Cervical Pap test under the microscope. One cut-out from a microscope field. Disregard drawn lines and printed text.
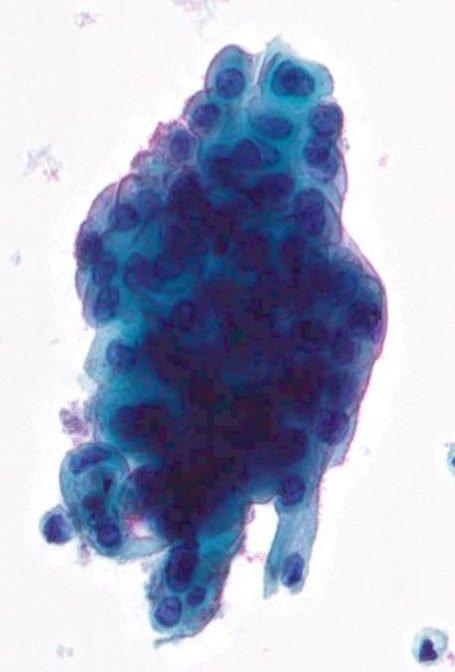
Finding: squamous metaplasia
Category: non-neoplastic finding